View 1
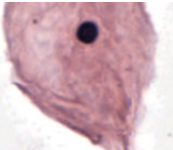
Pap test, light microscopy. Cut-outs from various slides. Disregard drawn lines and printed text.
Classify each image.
Interpretation: superficial squamous cell(s).
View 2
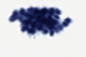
Interpretation: neutrophil(s).
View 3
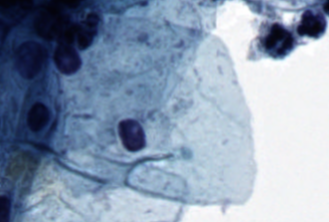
Intermediate squamous cell(s).
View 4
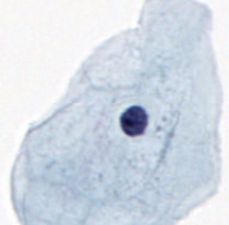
Intermediate squamous cell(s).